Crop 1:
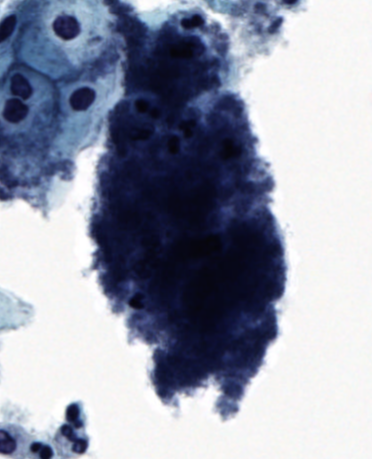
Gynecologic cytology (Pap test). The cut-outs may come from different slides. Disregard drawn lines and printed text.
Interpretation: Gardnerella vaginalis (shift in flora suggestive of bacterial vaginosis).
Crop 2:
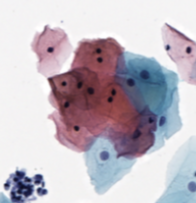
Superficial squamous cell(s). Category: normal cellular component.
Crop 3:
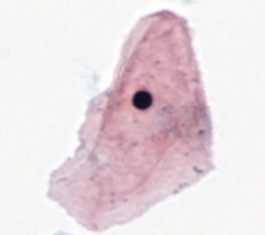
This shows superficial squamous cell(s).
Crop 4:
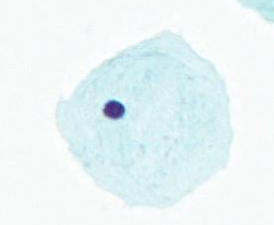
The finding here is superficial squamous cell(s).